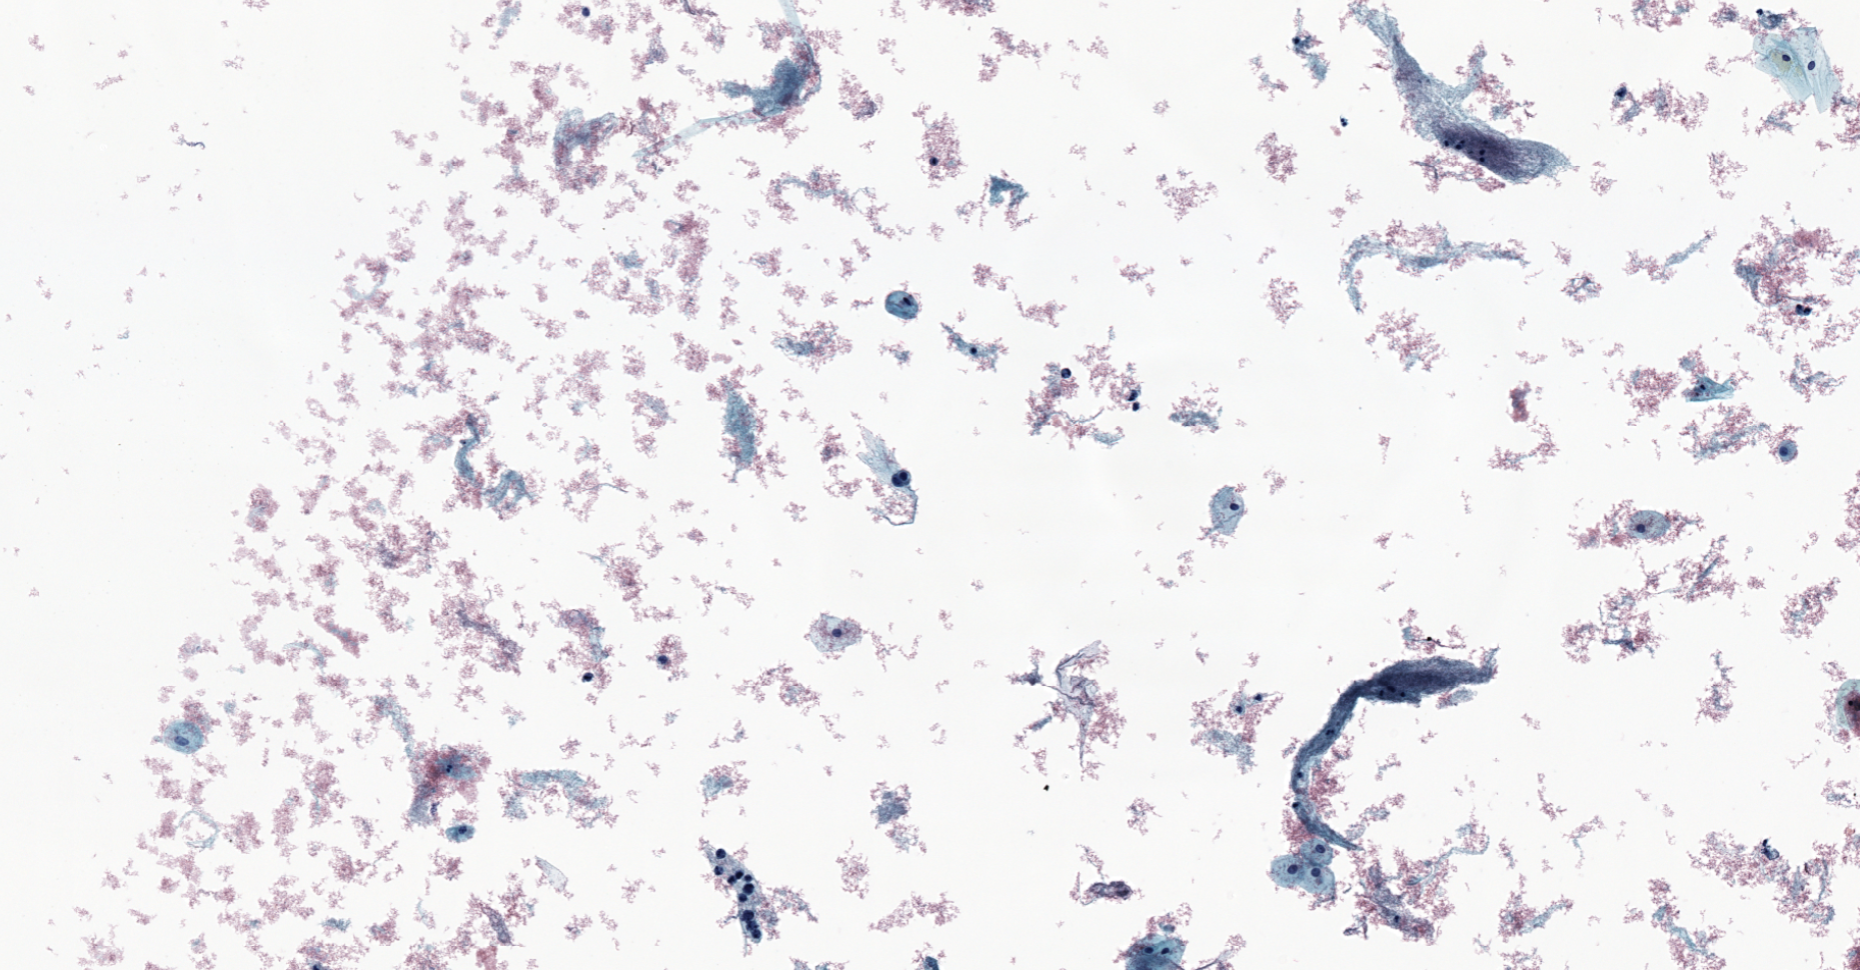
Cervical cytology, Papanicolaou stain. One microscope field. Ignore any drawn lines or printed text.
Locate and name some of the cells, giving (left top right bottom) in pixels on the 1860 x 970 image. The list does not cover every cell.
- (433 803 508 876): squamous metaplasia
- (1766 425 1806 486): squamous metaplasia